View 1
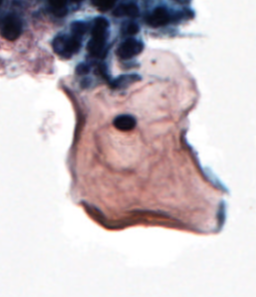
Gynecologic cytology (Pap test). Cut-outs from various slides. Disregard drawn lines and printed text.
Superficial squamous cell(s). Category: normal cellular component.
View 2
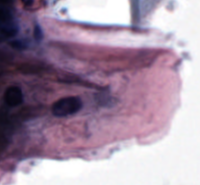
The finding here is superficial squamous cell(s).
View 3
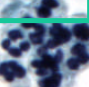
Neutrophil(s).
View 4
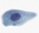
Seen here: squamous metaplasia (category: non-neoplastic finding).